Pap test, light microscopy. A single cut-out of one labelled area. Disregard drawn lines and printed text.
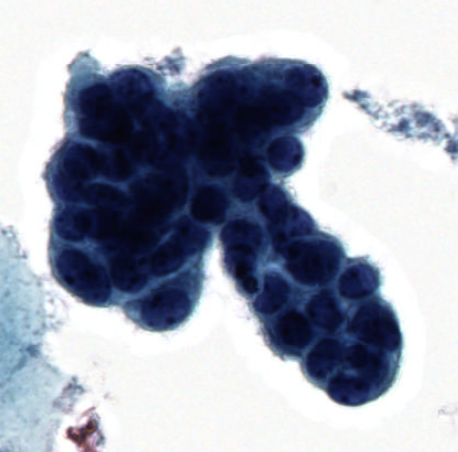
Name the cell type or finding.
Interpretation: atypical glandular cells, favor neoplastic.